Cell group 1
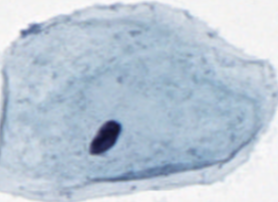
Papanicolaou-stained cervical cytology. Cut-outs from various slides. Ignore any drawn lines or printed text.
Finding: superficial squamous cell(s)
Category: normal cellular component
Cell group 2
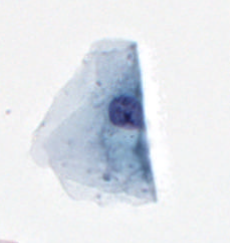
Finding: intermediate squamous cell(s)
Category: normal cellular component
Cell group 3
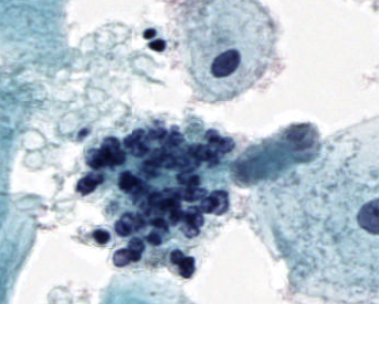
Finding: neutrophil(s)
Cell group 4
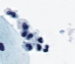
Finding: neutrophil(s)
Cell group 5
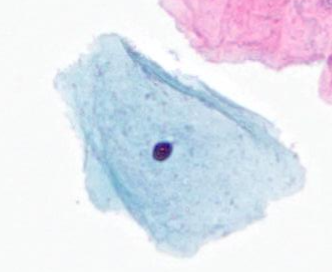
Finding: superficial squamous cell(s)
Category: normal cellular component